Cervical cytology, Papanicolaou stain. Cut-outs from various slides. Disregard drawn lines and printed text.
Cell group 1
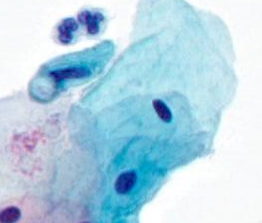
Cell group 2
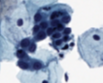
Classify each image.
Cell group 1: superficial squamous cell(s)
Cell group 2: squamous metaplasia